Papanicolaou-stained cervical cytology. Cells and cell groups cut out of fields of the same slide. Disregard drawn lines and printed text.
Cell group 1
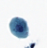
Finding: parabasal cell(s)
Category: normal cellular component
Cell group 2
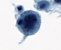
Finding: HSIL
Category: epithelial cell abnormality, squamous
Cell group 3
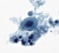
Finding: parabasal cell(s)
Category: normal cellular component
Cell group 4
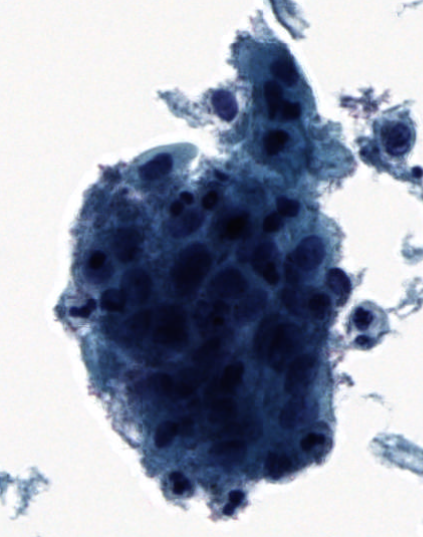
Finding: parabasal cell(s)
Category: normal cellular component